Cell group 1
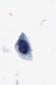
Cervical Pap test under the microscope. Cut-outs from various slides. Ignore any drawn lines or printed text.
Interpretation: ASC-H.
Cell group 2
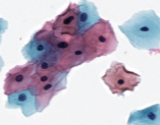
Interpretation: superficial squamous cell(s).
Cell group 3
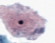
Superficial squamous cell(s).